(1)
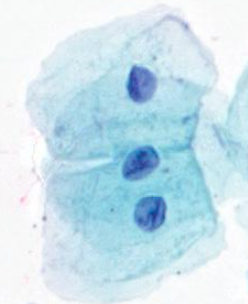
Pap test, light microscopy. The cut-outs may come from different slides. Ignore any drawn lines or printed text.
Finding: intermediate squamous cell(s)
Category: normal cellular component
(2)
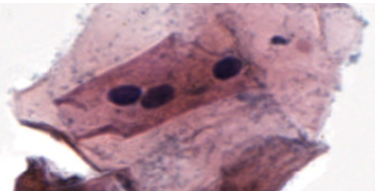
Finding: superficial squamous cell(s)
Category: normal cellular component
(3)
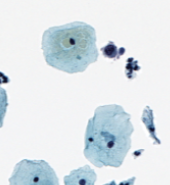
Finding: intermediate squamous cell(s)
Category: normal cellular component
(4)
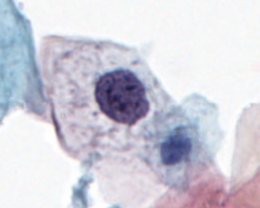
Finding: low-grade squamous intraepithelial lesion (LSIL)
Category: epithelial cell abnormality, squamous
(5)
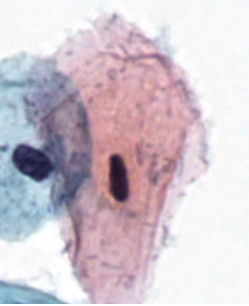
Finding: superficial squamous cell(s)
Category: normal cellular component
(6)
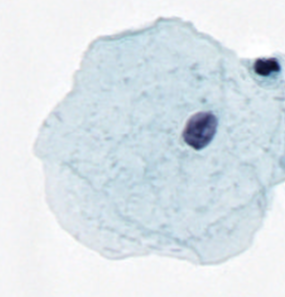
Finding: intermediate squamous cell(s)
Category: normal cellular component